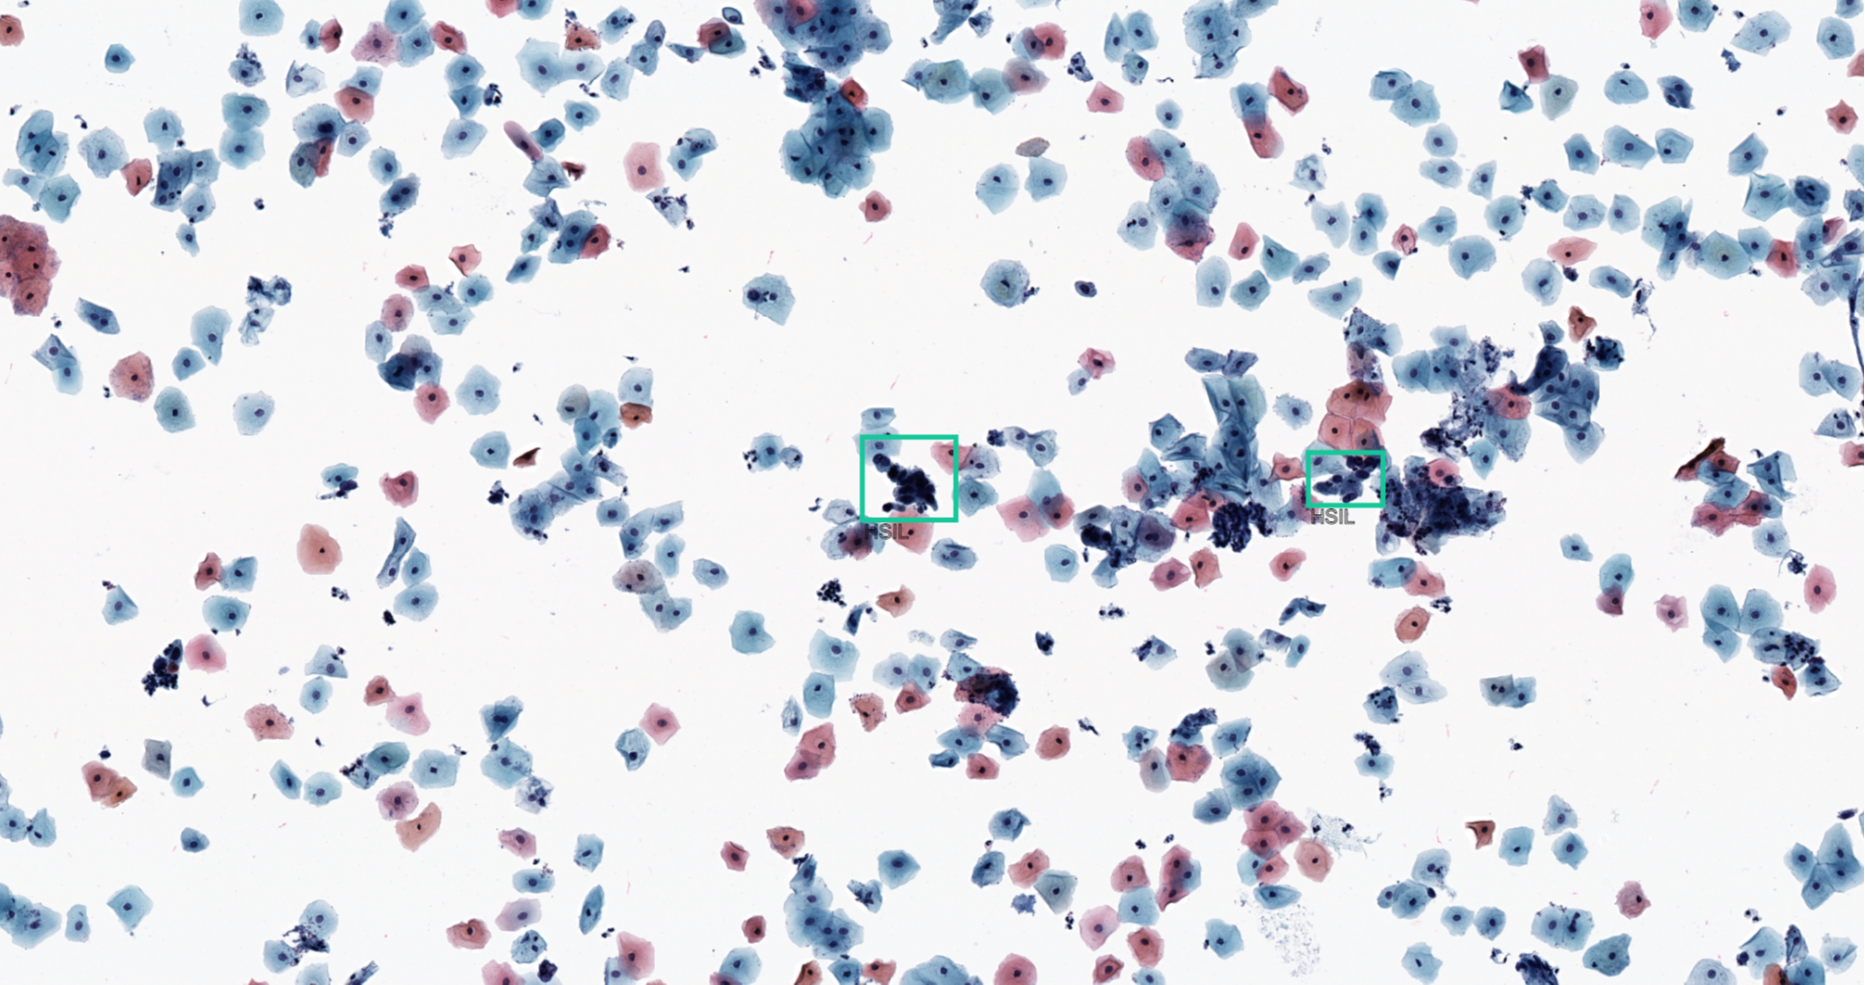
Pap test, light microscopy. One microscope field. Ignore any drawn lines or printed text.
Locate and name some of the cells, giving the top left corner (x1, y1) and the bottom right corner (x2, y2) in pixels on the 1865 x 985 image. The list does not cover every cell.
Endocervical glandular cell(s) at x1=1206, y1=490, x2=1282, y2=558